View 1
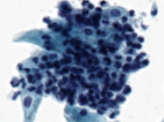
Pap test, light microscopy.
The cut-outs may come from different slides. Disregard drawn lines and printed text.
Read as polymorphonuclear neutrophil(s).
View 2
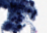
Read as polymorphonuclear neutrophil(s).
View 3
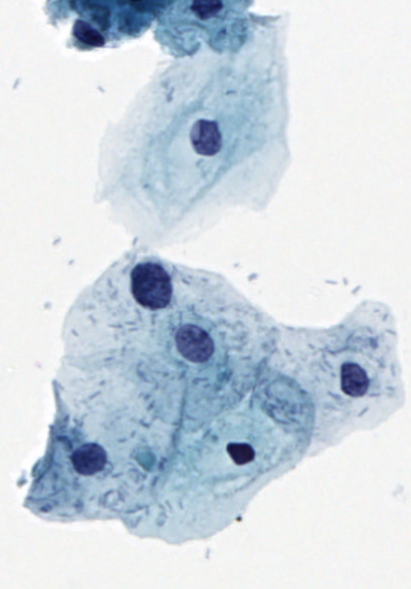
This shows intermediate squamous cell(s).
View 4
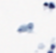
Seen here: Trichomonas vaginalis (category: organism).